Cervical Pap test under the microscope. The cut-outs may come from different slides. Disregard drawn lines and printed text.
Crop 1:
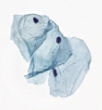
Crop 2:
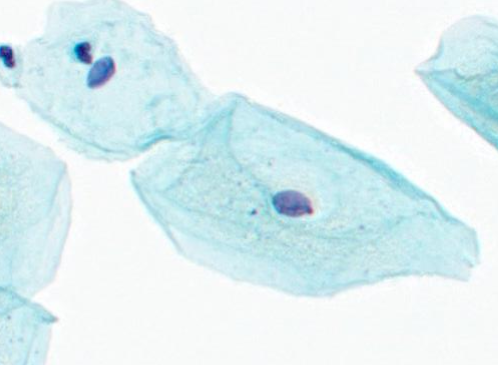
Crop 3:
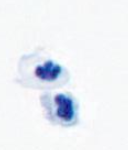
Crop 1: superficial squamous cell(s)
Crop 2: intermediate squamous cell(s)
Crop 3: neutrophil(s)